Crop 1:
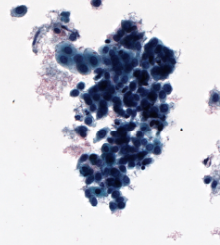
Cervical Pap test under the microscope.
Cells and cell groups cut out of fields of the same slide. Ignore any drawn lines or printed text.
{"finding": "squamous cell carcinoma", "category": "epithelial cell abnormality, squamous"}
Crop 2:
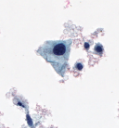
{"finding": "ASC-H", "category": "epithelial cell abnormality, squamous"}
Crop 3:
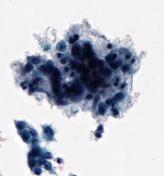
{"finding": "squamous metaplasia", "category": "non-neoplastic finding"}